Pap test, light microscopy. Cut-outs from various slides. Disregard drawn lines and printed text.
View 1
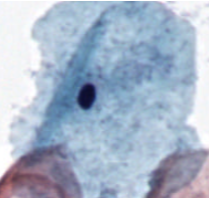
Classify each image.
Read as superficial squamous cell(s).
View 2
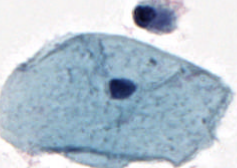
The finding here is superficial squamous cell(s).
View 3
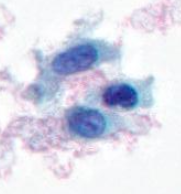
Endocervical cell(s). Category: normal cellular component.
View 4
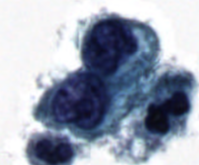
Read as adenocarcinoma in situ (AIS).
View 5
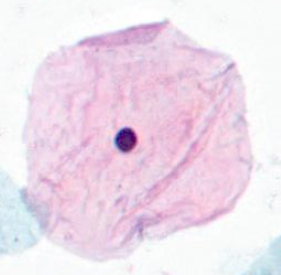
Superficial squamous cell(s).
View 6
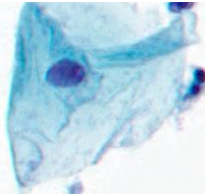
Intermediate squamous cell(s). Category: normal cellular component.
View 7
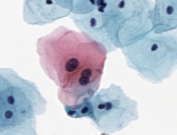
Atypical squamous cells of undetermined significance (ASC-US). Category: epithelial cell abnormality, squamous.
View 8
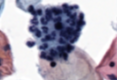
Read as polymorphonuclear neutrophil(s).